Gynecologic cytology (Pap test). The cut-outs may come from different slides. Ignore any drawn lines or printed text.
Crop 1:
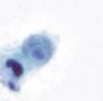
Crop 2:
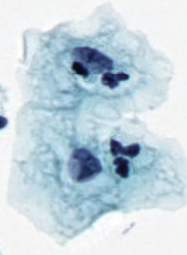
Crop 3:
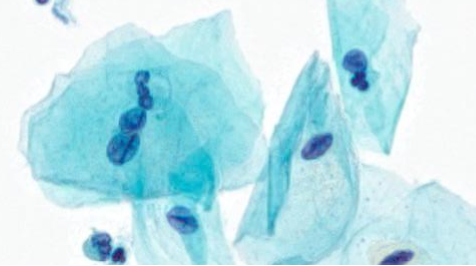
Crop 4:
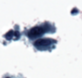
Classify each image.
Crop 1: Trichomonas vaginalis
Crop 2: intermediate squamous cell(s)
Crop 3: intermediate squamous cell(s)
Crop 4: atypical glandular cells, NOS